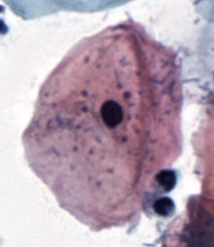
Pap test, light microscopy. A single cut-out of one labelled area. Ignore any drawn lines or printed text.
Finding: superficial squamous cell(s)
Category: normal cellular component